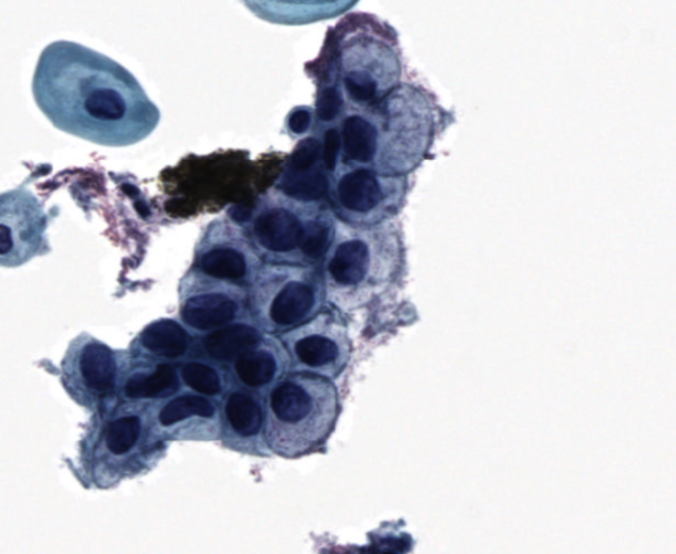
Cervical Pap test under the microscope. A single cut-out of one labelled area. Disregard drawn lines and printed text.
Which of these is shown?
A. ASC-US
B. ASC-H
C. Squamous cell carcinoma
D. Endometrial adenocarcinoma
B. ASC-H